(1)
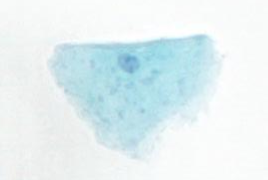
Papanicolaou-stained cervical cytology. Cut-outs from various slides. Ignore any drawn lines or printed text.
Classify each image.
Interpretation: intermediate squamous cell(s).
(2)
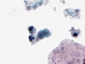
This shows Trichomonas vaginalis.
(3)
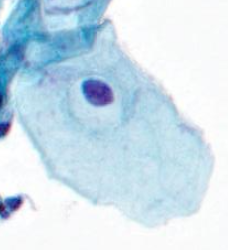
This shows intermediate squamous cell(s).
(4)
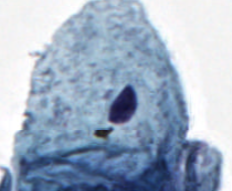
The finding here is intermediate squamous cell(s).
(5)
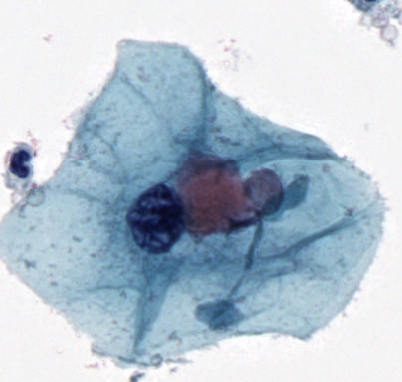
Read as intermediate squamous cell(s).